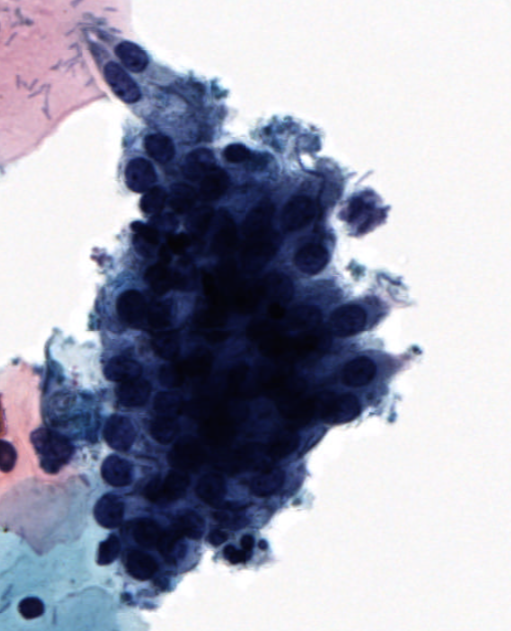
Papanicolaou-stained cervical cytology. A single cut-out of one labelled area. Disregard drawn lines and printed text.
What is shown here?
Endocervical cell(s).